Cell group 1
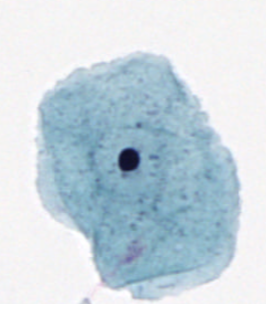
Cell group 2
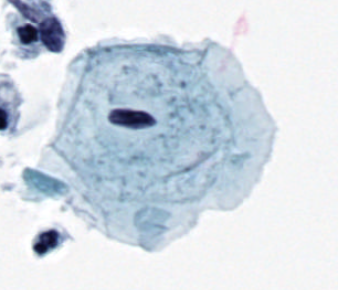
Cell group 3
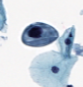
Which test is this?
Pap test, light microscopy.
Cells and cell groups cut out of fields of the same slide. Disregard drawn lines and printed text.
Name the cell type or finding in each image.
Cell group 1: superficial squamous cell(s)
Cell group 2: intermediate squamous cell(s)
Cell group 3: atypical squamous cells, cannot exclude HSIL (ASC-H)